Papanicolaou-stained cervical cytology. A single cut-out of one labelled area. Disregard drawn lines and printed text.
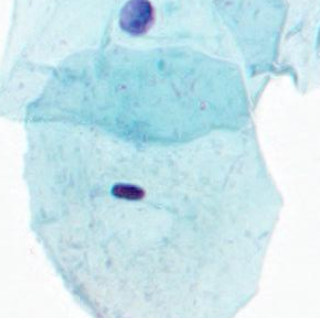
{"finding": "superficial squamous cell(s)", "category": "normal cellular component"}